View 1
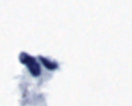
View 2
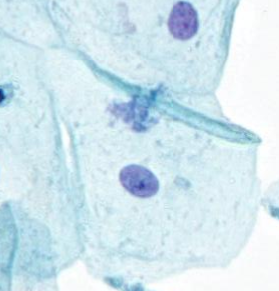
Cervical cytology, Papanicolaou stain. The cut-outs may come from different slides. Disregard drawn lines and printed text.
View 1: polymorphonuclear neutrophil(s)
View 2: intermediate squamous cell(s)